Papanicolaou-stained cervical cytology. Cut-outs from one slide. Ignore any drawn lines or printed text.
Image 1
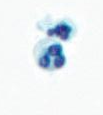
This shows neutrophil(s).
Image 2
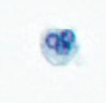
Neutrophil(s).
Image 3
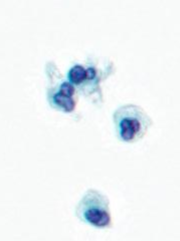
The finding here is neutrophil(s).
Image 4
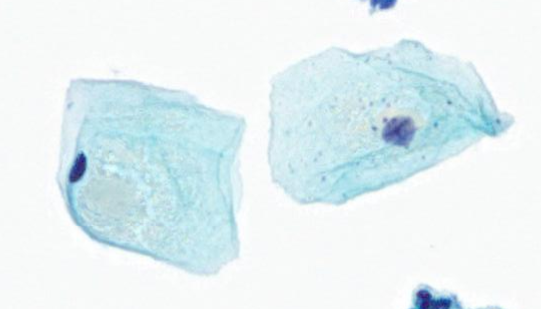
Intermediate squamous cell(s). Category: normal cellular component.